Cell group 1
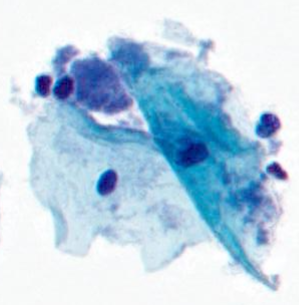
Papanicolaou-stained cervical cytology.
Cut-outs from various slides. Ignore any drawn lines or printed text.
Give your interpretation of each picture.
Gardnerella vaginalis.
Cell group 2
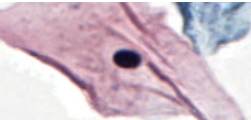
Superficial squamous cell(s).
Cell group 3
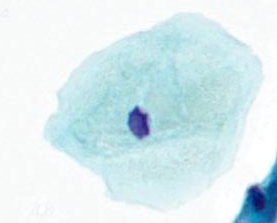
Seen here: superficial squamous cell(s) (category: normal cellular component).
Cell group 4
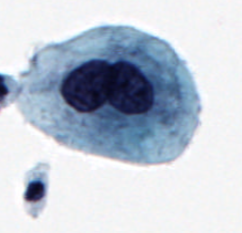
Read as atypical squamous cells, cannot exclude HSIL (ASC-H).
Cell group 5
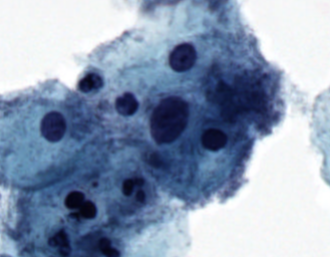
The finding here is atypical squamous cells of undetermined significance (ASC-US).
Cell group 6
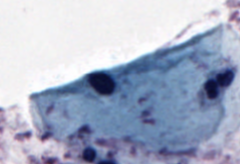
Seen here: intermediate squamous cell(s) (category: normal cellular component).
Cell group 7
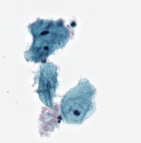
Superficial squamous cell(s). Category: normal cellular component.
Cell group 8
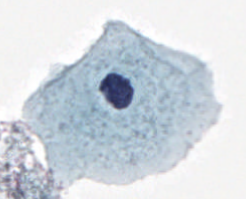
Seen here: intermediate squamous cell(s) (category: normal cellular component).